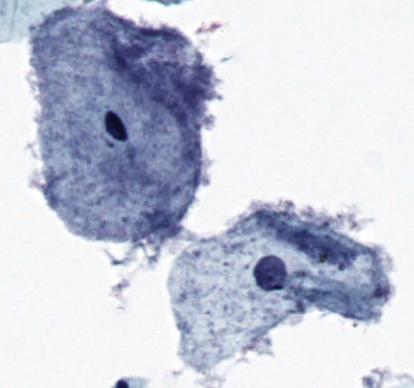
Cervical cytology, Papanicolaou stain.
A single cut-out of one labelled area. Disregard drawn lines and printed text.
Seen here: Gardnerella vaginalis (category: organism).